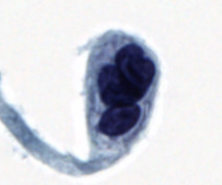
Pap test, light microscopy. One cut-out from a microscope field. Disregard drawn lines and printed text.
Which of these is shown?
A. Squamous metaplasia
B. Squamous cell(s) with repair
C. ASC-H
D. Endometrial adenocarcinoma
C. ASC-H